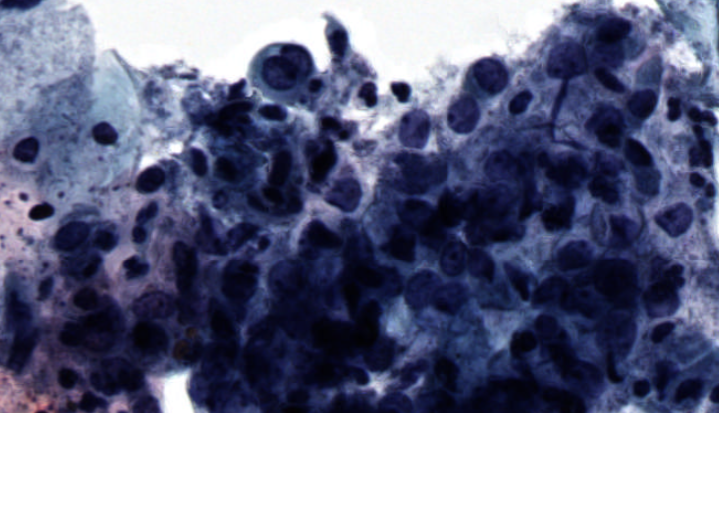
Cervical Pap test under the microscope.
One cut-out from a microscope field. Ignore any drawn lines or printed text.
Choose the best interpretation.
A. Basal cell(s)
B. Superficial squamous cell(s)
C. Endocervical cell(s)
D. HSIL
D. HSIL